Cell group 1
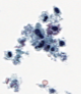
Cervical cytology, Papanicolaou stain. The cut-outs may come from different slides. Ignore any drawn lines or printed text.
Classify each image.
Neutrophil(s).
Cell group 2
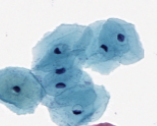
This shows intermediate squamous cell(s).
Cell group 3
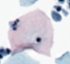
Interpretation: superficial squamous cell(s).
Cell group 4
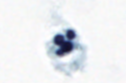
Read as neutrophil(s).
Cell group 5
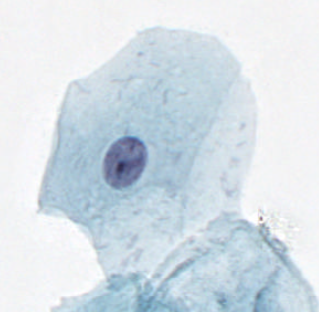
This shows intermediate squamous cell(s).
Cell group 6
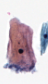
Superficial squamous cell(s). Category: normal cellular component.
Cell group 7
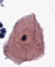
Seen here: superficial squamous cell(s) (category: normal cellular component).
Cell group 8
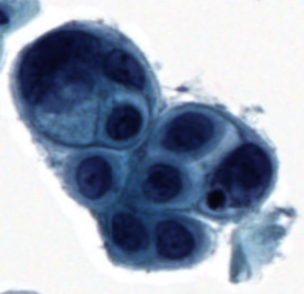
Seen here: squamous metaplasia (category: non-neoplastic finding).